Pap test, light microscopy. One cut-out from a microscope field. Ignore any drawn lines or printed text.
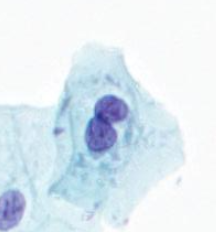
{"finding": "LSIL", "category": "epithelial cell abnormality, squamous"}